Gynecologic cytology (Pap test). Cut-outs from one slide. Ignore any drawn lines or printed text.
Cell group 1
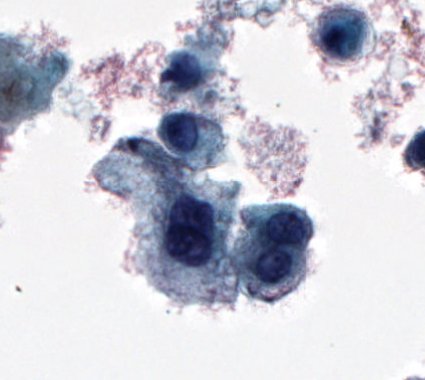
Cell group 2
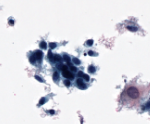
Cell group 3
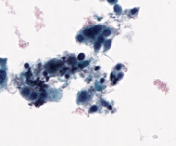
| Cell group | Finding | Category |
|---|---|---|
| 1 | HSIL | epithelial cell abnormality, squamous |
| 2 | squamous metaplasia | non-neoplastic finding |
| 3 | squamous cell carcinoma (SCC) | epithelial cell abnormality, squamous |